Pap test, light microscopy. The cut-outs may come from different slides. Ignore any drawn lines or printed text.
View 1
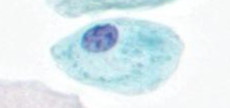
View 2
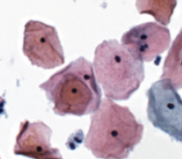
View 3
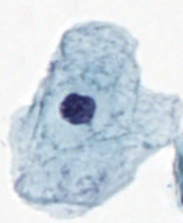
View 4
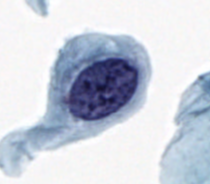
View 1: parabasal cell(s)
View 2: superficial squamous cell(s)
View 3: intermediate squamous cell(s)
View 4: low-grade squamous intraepithelial lesion (LSIL)